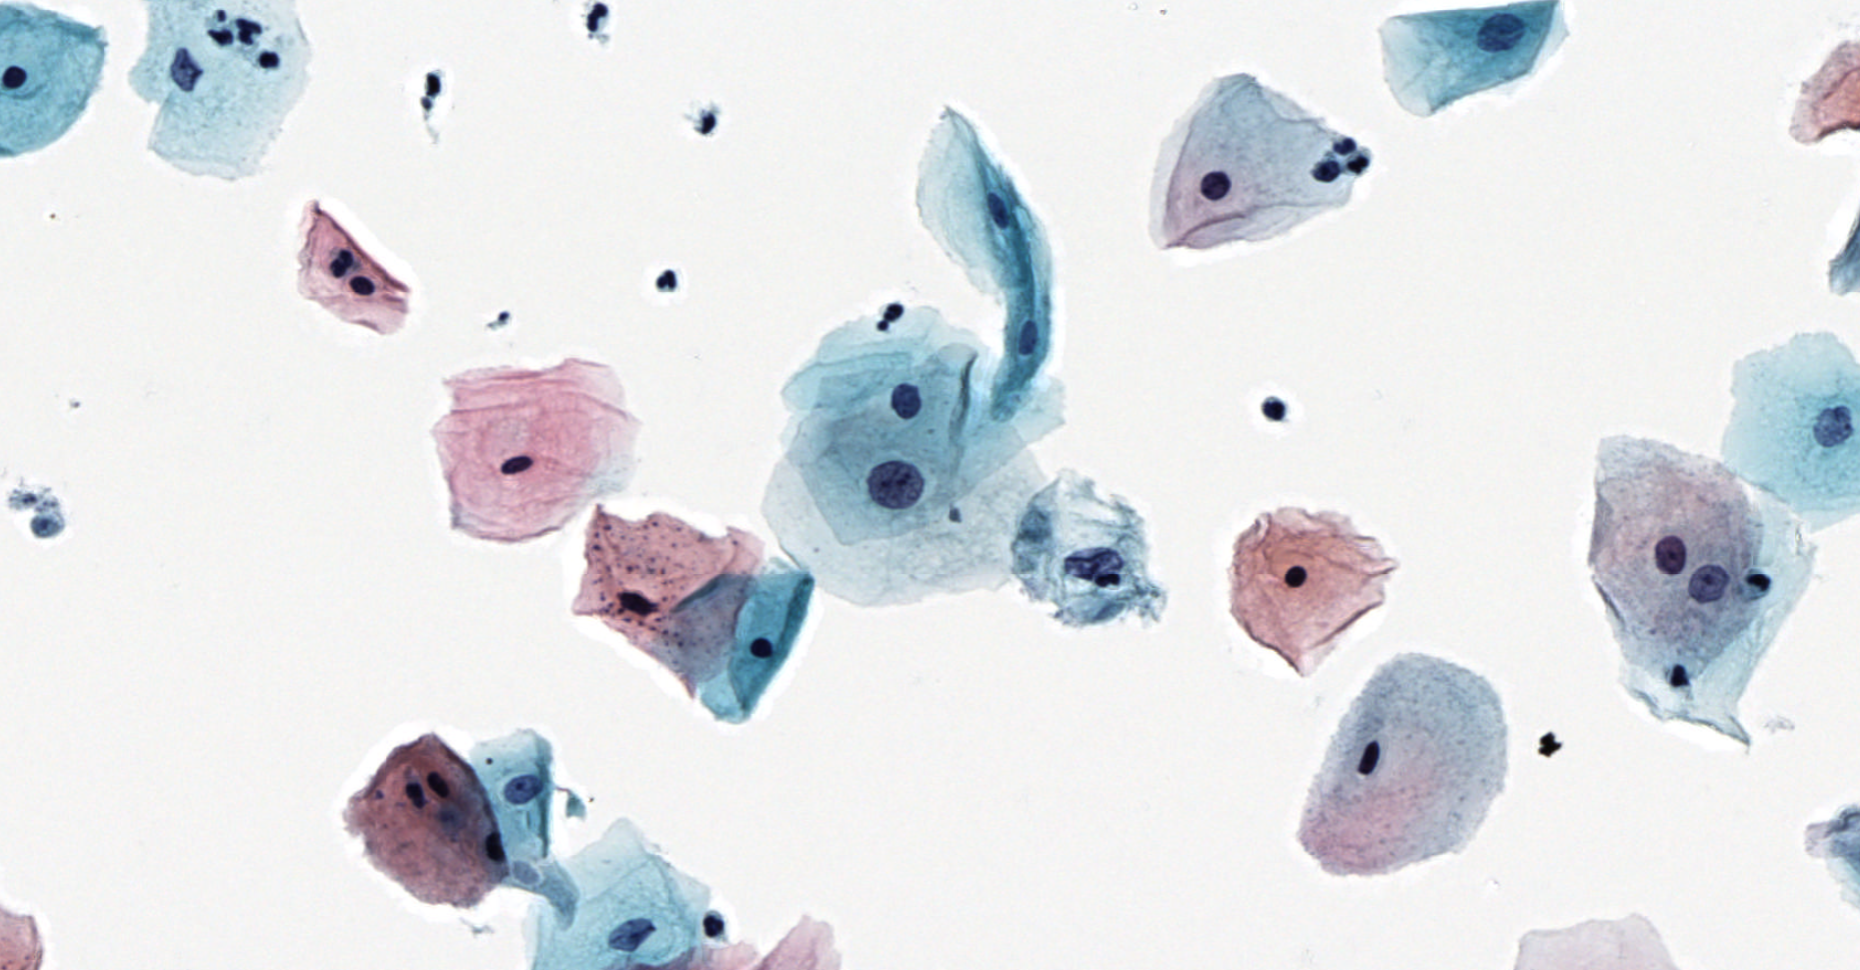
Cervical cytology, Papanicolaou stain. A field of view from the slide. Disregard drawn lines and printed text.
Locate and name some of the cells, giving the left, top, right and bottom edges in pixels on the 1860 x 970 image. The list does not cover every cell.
1. Superficial squamous cell(s): left=265, top=190, right=434, bottom=373
2. Superficial squamous cell(s): left=328, top=681, right=554, bottom=936
3. Neutrophil(s): left=355, top=38, right=484, bottom=144
4. Superficial squamous cell(s): left=427, top=357, right=654, bottom=570
5. Neutrophil(s): left=608, top=228, right=713, bottom=328
6. Neutrophil(s): left=663, top=81, right=762, bottom=172
7. Squamous cell(s) with repair: left=756, top=319, right=1034, bottom=581
8. Superficial squamous cell(s): left=1106, top=72, right=1412, bottom=294
9. Superficial squamous cell(s): left=1192, top=475, right=1407, bottom=688
10. Neutrophil(s): left=1233, top=375, right=1321, bottom=457
11. Intermediate squamous cell(s): left=1554, top=416, right=1819, bottom=721